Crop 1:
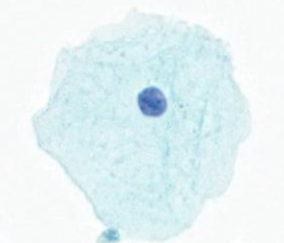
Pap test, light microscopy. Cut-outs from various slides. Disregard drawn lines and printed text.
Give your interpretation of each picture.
Interpretation: intermediate squamous cell(s).
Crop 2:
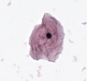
Superficial squamous cell(s).